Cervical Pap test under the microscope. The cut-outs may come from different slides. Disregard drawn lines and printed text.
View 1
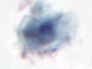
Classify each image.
Read as Trichomonas vaginalis.
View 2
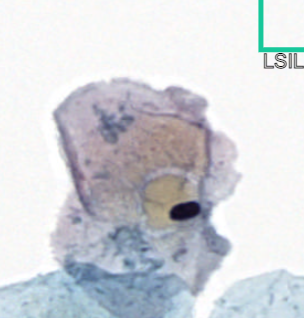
Superficial squamous cell(s).
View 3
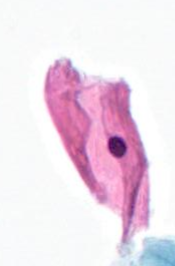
The finding here is superficial squamous cell(s).
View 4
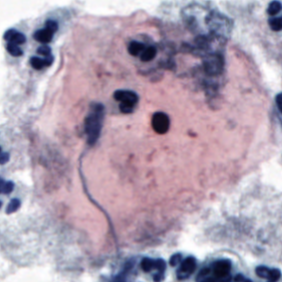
The finding here is superficial squamous cell(s).